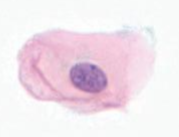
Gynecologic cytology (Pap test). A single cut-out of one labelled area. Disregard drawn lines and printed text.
{"finding": "keratotic change", "category": "non-neoplastic finding"}